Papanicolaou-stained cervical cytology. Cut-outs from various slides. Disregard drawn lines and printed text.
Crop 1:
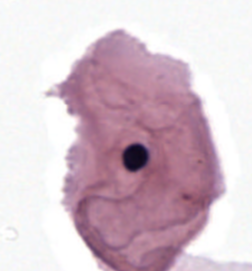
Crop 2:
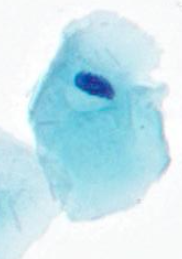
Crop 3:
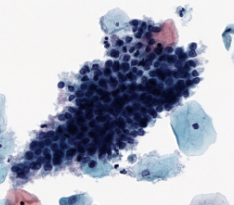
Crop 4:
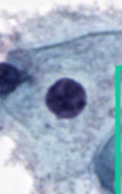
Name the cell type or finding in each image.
Crop 1: superficial squamous cell(s)
Crop 2: superficial squamous cell(s)
Crop 3: endocervical cell(s)
Crop 4: intermediate squamous cell(s)